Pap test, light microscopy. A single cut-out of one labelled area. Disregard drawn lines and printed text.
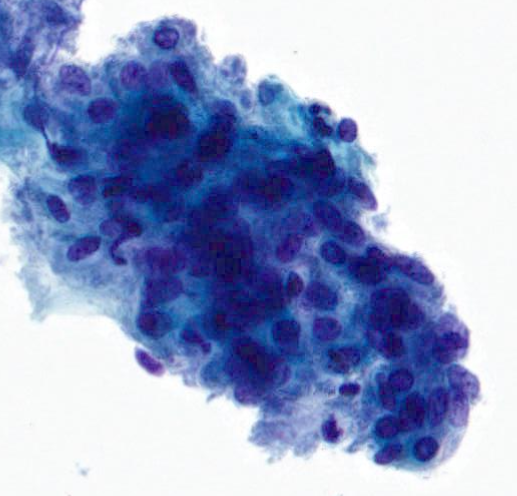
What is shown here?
Read as endocervical cell(s).